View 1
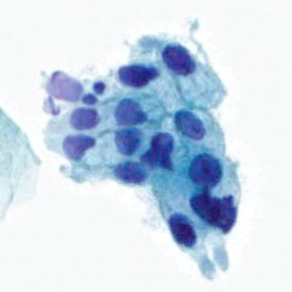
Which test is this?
Gynecologic cytology (Pap test).
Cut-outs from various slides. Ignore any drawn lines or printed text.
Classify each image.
Seen here: endocervical cell(s) (category: normal cellular component).
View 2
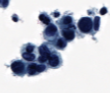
ASC-H.
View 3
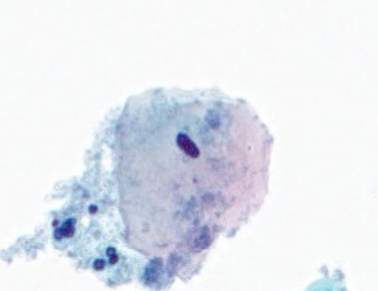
The finding here is superficial squamous cell(s).
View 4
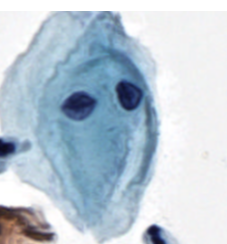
The finding here is intermediate squamous cell(s).
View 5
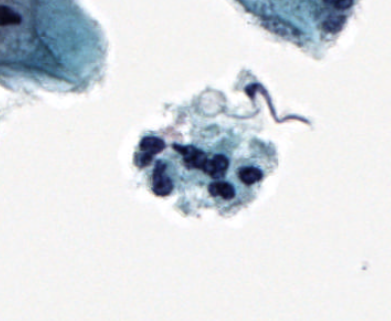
Interpretation: neutrophil(s).
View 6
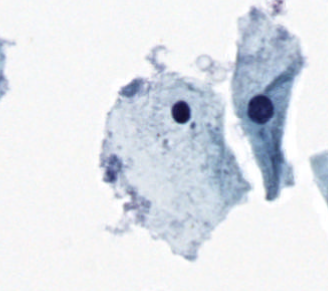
Intermediate squamous cell(s).